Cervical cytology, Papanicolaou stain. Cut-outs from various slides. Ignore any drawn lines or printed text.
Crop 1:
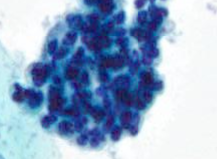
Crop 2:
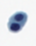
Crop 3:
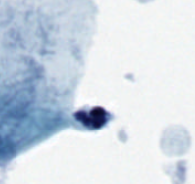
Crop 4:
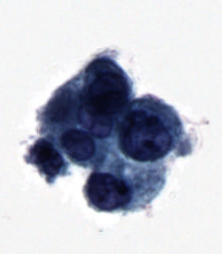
Crop 1: polymorphonuclear neutrophil(s)
Crop 2: squamous metaplasia
Crop 3: polymorphonuclear neutrophil(s)
Crop 4: ASC-H